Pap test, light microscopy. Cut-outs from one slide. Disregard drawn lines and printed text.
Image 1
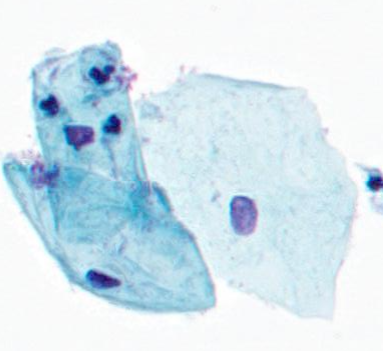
Finding: intermediate squamous cell(s)
Category: normal cellular component
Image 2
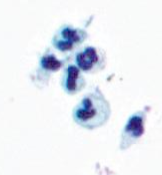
Finding: neutrophil(s)